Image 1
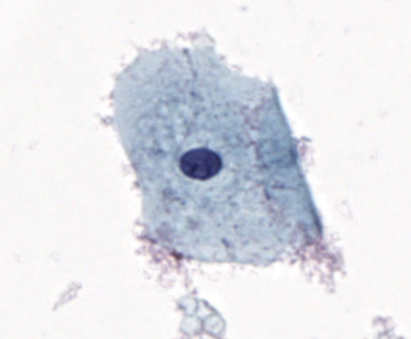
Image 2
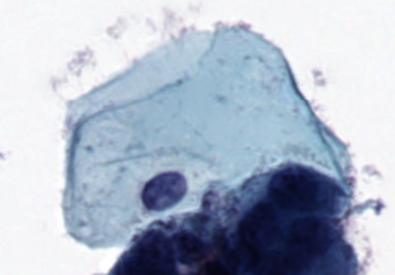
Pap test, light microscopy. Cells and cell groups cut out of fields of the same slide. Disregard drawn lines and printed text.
Image 1: intermediate squamous cell(s)
Image 2: intermediate squamous cell(s)